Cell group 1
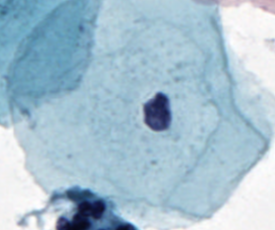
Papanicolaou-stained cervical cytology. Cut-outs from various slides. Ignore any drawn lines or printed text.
Intermediate squamous cell(s). Category: normal cellular component.
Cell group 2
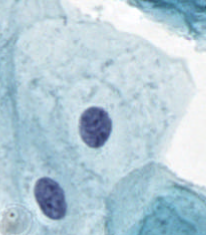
Interpretation: intermediate squamous cell(s).